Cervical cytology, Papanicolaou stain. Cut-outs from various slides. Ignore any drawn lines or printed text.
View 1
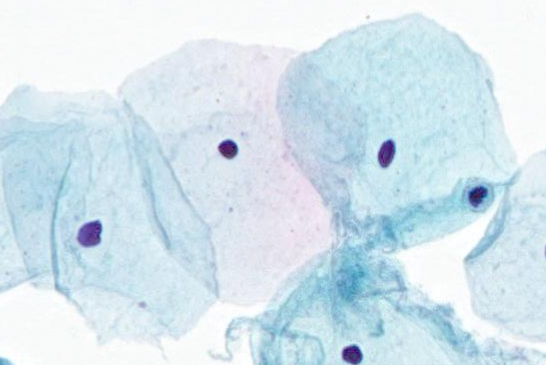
Superficial squamous cell(s). Category: normal cellular component.
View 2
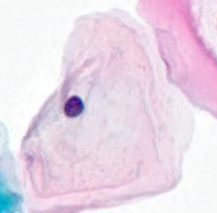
This shows superficial squamous cell(s).
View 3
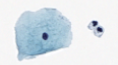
Superficial squamous cell(s).
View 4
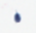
This shows Trichomonas vaginalis.